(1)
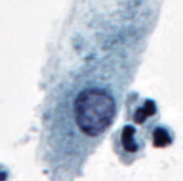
Papanicolaou-stained cervical cytology.
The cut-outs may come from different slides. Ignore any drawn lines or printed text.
{"finding": "intermediate squamous cell(s)", "category": "normal cellular component"}
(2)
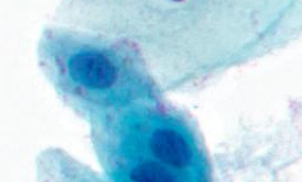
{"finding": "squamous metaplasia", "category": "non-neoplastic finding"}
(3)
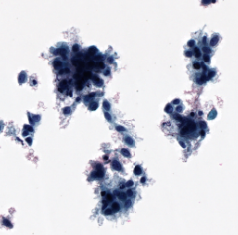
{"finding": "ASC-H", "category": "epithelial cell abnormality, squamous"}
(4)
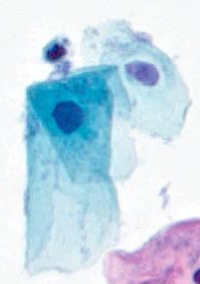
{"finding": "intermediate squamous cell(s)", "category": "normal cellular component"}